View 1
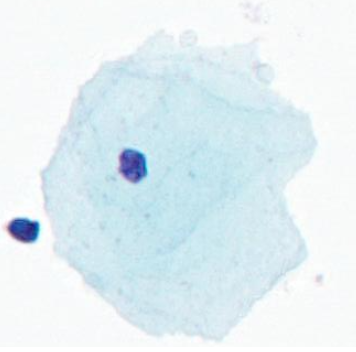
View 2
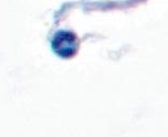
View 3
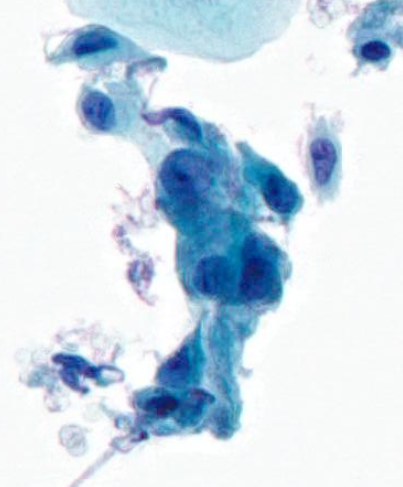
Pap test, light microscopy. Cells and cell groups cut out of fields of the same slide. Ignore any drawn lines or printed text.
View 1: superficial squamous cell(s)
View 2: neutrophil(s)
View 3: squamous metaplasia